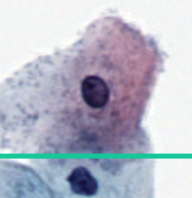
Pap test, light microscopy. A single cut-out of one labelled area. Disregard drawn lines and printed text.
Finding: intermediate squamous cell(s)
Category: normal cellular component